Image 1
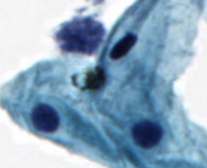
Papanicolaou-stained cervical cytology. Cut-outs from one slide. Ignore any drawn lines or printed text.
Superficial squamous cell(s).
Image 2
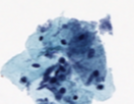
Read as Gardnerella vaginalis (shift in flora suggestive of bacterial vaginosis).
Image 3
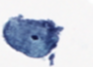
Interpretation: Gardnerella vaginalis (shift in flora suggestive of bacterial vaginosis).
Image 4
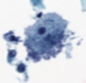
Gardnerella vaginalis (shift in flora suggestive of bacterial vaginosis). Category: organism.
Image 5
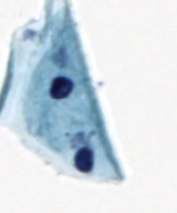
The finding here is superficial squamous cell(s).
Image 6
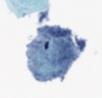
This shows Gardnerella vaginalis (shift in flora suggestive of bacterial vaginosis).